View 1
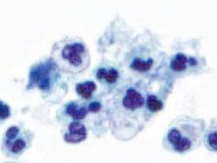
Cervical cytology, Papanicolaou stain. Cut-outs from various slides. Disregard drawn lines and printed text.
Neutrophil(s).
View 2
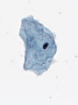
Interpretation: intermediate squamous cell(s).
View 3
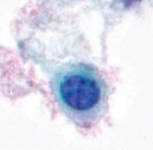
The finding here is HSIL.
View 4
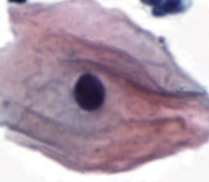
This shows superficial squamous cell(s).
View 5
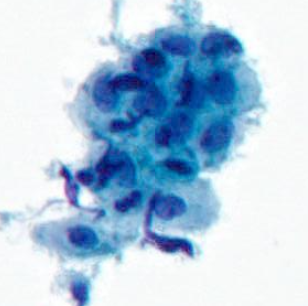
Seen here: parabasal cell(s) (category: normal cellular component).
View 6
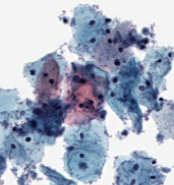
The finding here is Gardnerella vaginalis.